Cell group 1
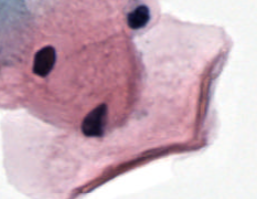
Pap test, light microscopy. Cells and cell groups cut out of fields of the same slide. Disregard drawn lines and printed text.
Superficial squamous cell(s). Category: normal cellular component.
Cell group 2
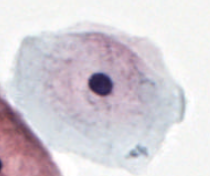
Read as superficial squamous cell(s).
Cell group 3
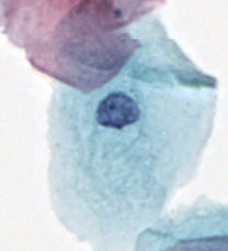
The finding here is intermediate squamous cell(s).
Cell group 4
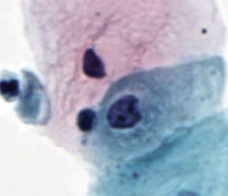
Seen here: squamous cell(s) with repair (category: non-neoplastic finding).
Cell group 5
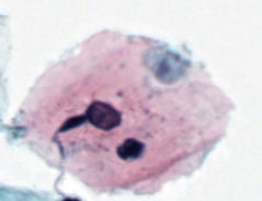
Superficial squamous cell(s). Category: normal cellular component.
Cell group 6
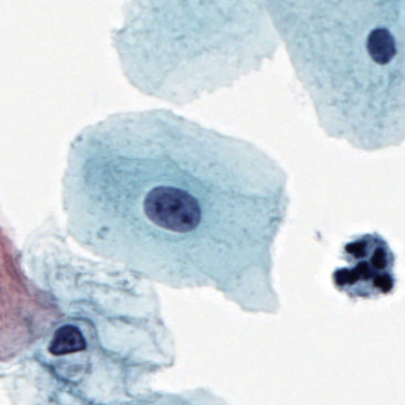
Intermediate squamous cell(s). Category: normal cellular component.